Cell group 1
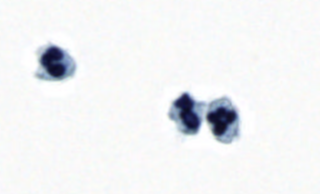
Pap test, light microscopy.
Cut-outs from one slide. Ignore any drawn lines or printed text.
Finding: polymorphonuclear neutrophil(s)
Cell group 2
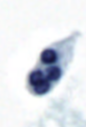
Finding: polymorphonuclear neutrophil(s)
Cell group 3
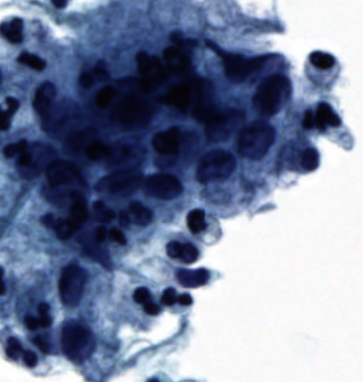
Finding: endocervical cell(s)
Category: normal cellular component
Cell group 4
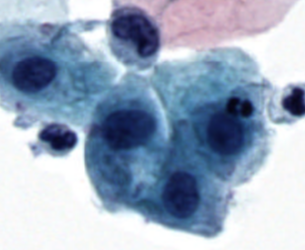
Finding: parabasal cell(s)
Category: normal cellular component
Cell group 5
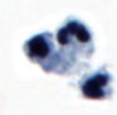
Finding: polymorphonuclear neutrophil(s)
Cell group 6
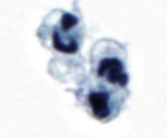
Finding: polymorphonuclear neutrophil(s)
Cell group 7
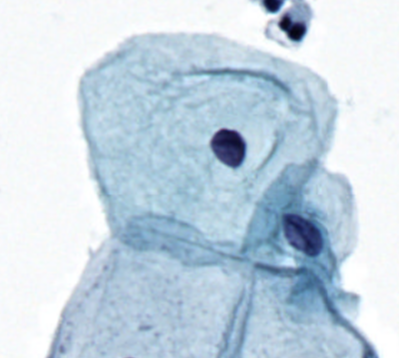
Finding: intermediate squamous cell(s)
Category: normal cellular component
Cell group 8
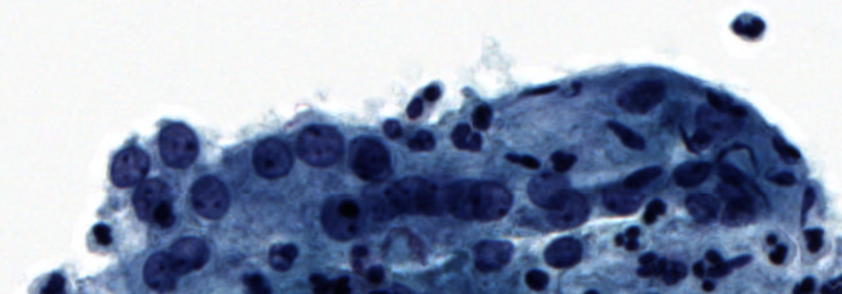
Finding: endocervical cell(s)
Category: normal cellular component